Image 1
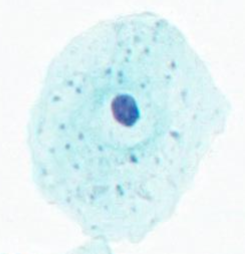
Cervical cytology, Papanicolaou stain.
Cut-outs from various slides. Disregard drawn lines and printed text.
Seen here: intermediate squamous cell(s) (category: normal cellular component).
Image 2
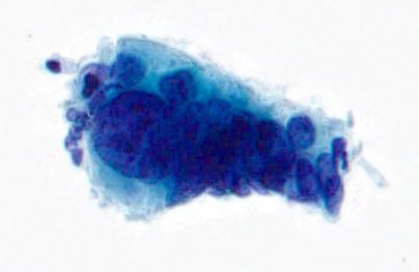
Seen here: atypical endocervical cells, favor neoplastic (category: epithelial cell abnormality, glandular).